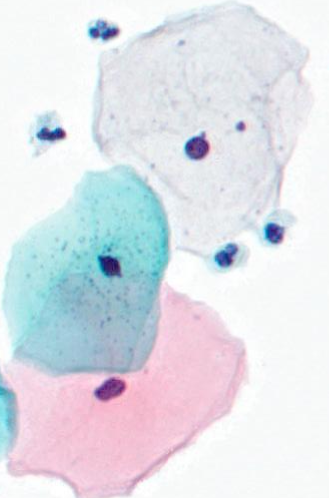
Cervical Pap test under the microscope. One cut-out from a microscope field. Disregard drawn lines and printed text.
Superficial squamous cell(s).